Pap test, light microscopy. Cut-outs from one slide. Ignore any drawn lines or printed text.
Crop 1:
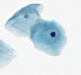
Finding: superficial squamous cell(s)
Category: normal cellular component
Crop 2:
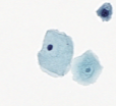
Finding: superficial squamous cell(s)
Category: normal cellular component
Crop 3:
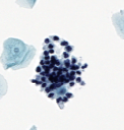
Finding: polymorphonuclear neutrophil(s)
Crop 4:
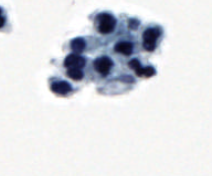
Finding: polymorphonuclear neutrophil(s)
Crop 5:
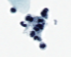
Finding: polymorphonuclear neutrophil(s)
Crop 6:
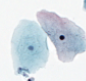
Finding: superficial squamous cell(s)
Category: normal cellular component